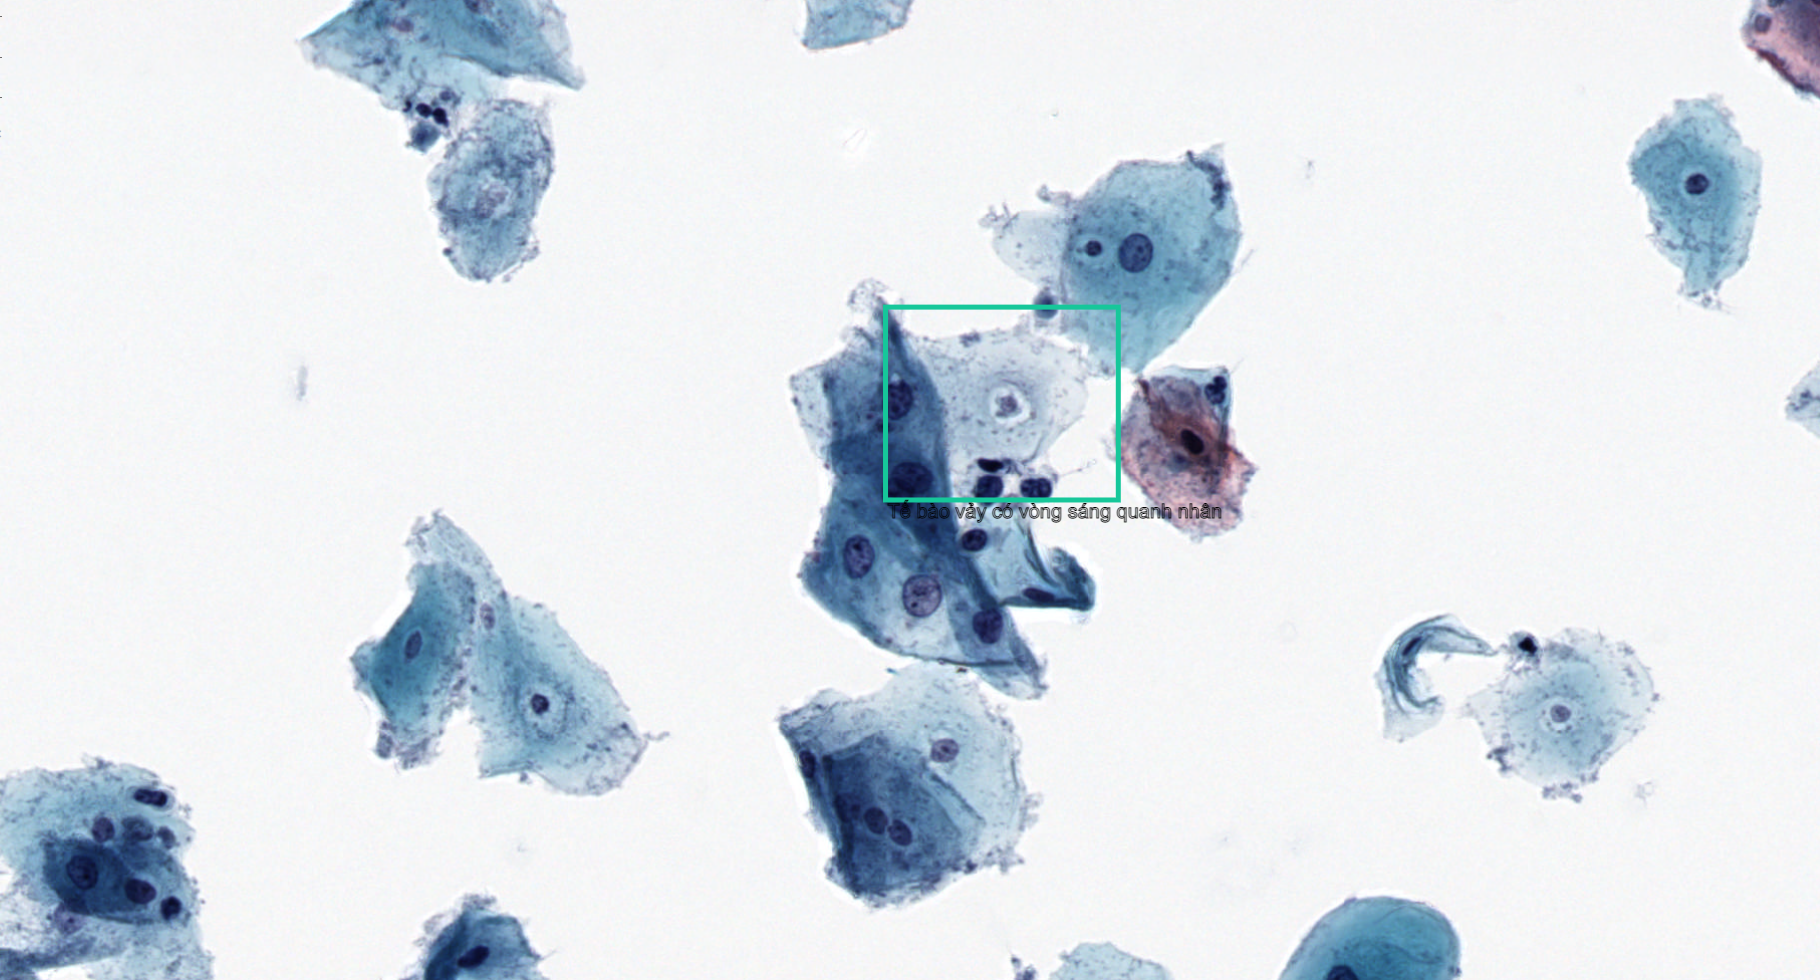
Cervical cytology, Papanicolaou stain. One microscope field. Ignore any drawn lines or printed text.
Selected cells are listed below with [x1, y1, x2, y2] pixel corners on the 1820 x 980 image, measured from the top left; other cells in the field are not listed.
- [417, 596, 669, 801]: squamous cell(s) with a perinuclear halo
- [886, 307, 1118, 500]: squamous cell(s) with a perinuclear halo
- [1431, 586, 1697, 840]: squamous cell(s) with a perinuclear halo